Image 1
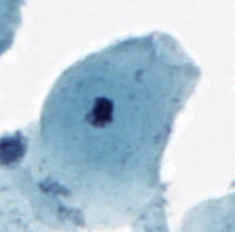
Cervical cytology, Papanicolaou stain.
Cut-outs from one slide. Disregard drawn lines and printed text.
Finding: intermediate squamous cell(s)
Category: normal cellular component
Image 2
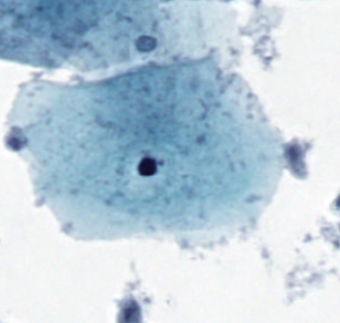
Finding: superficial squamous cell(s)
Category: normal cellular component
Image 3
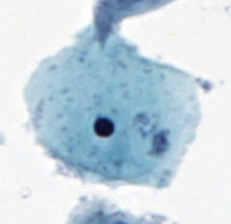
Finding: superficial squamous cell(s)
Category: normal cellular component
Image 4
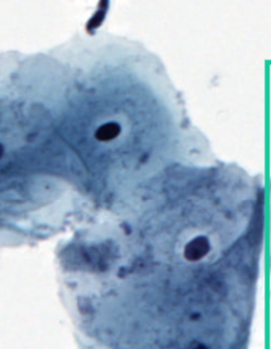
Finding: shift in flora suggestive of bacterial vaginosis
Category: organism